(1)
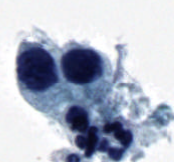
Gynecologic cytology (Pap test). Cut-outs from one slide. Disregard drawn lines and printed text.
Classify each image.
Seen here: atypical glandular cells, favor neoplastic (AGC-FN) (category: epithelial cell abnormality, glandular).
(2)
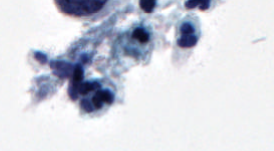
The finding here is neutrophil(s).
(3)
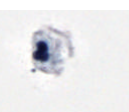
This shows neutrophil(s).
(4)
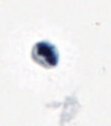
Read as neutrophil(s).